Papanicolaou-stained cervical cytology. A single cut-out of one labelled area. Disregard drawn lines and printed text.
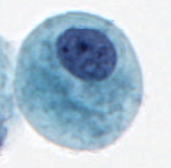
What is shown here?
Parabasal cell(s).